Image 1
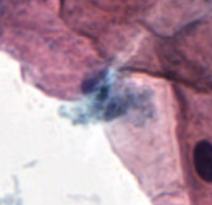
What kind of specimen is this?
Pap test, light microscopy.
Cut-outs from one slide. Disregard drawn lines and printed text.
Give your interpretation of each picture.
This shows Trichomonas vaginalis.
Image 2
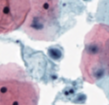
Interpretation: Trichomonas vaginalis.
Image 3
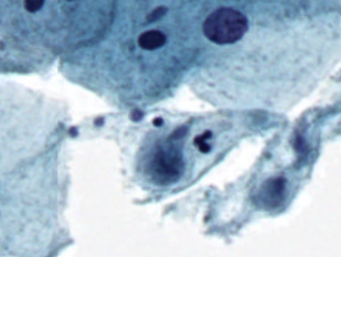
Trichomonas vaginalis.
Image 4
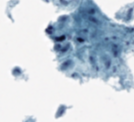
Trichomonas vaginalis. Category: organism.
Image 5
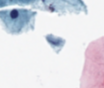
Trichomonas vaginalis.
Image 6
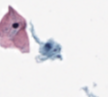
This shows Trichomonas vaginalis.
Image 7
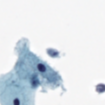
The finding here is Trichomonas vaginalis.
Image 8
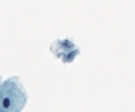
Trichomonas vaginalis. Category: organism.